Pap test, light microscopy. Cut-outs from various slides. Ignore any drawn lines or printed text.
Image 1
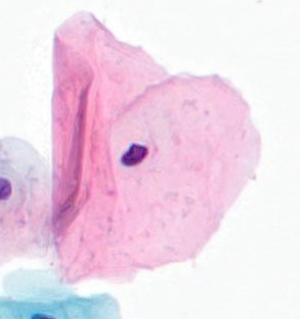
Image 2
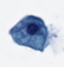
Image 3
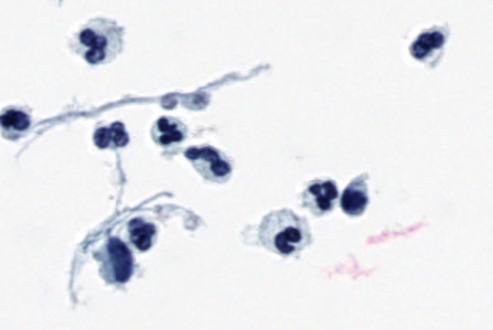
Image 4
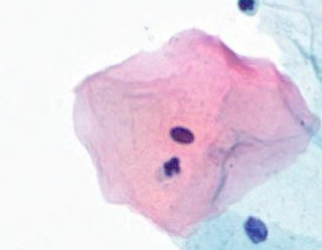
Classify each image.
Image 1: superficial squamous cell(s)
Image 2: atypical squamous cells of undetermined significance (ASC-US)
Image 3: polymorphonuclear neutrophil(s)
Image 4: superficial squamous cell(s)